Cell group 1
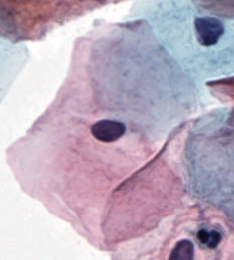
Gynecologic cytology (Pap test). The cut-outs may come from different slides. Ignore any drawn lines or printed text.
Finding: superficial squamous cell(s)
Category: normal cellular component
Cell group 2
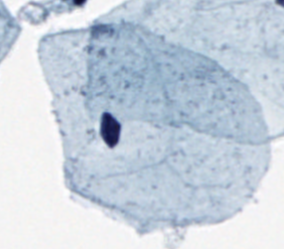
Finding: superficial squamous cell(s)
Category: normal cellular component
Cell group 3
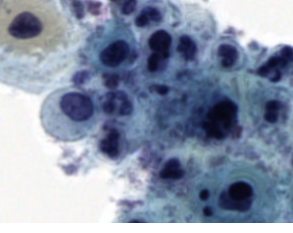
Finding: atypical squamous cells, cannot exclude HSIL (ASC-H)
Category: epithelial cell abnormality, squamous